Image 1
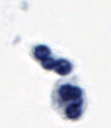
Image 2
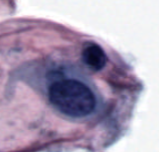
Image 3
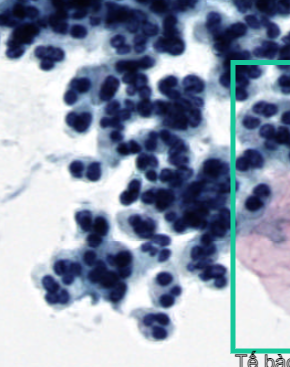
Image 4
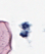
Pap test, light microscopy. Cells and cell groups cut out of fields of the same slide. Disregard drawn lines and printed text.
Image 1: polymorphonuclear neutrophil(s)
Image 2: endocervical cell(s)
Image 3: polymorphonuclear neutrophil(s)
Image 4: polymorphonuclear neutrophil(s)